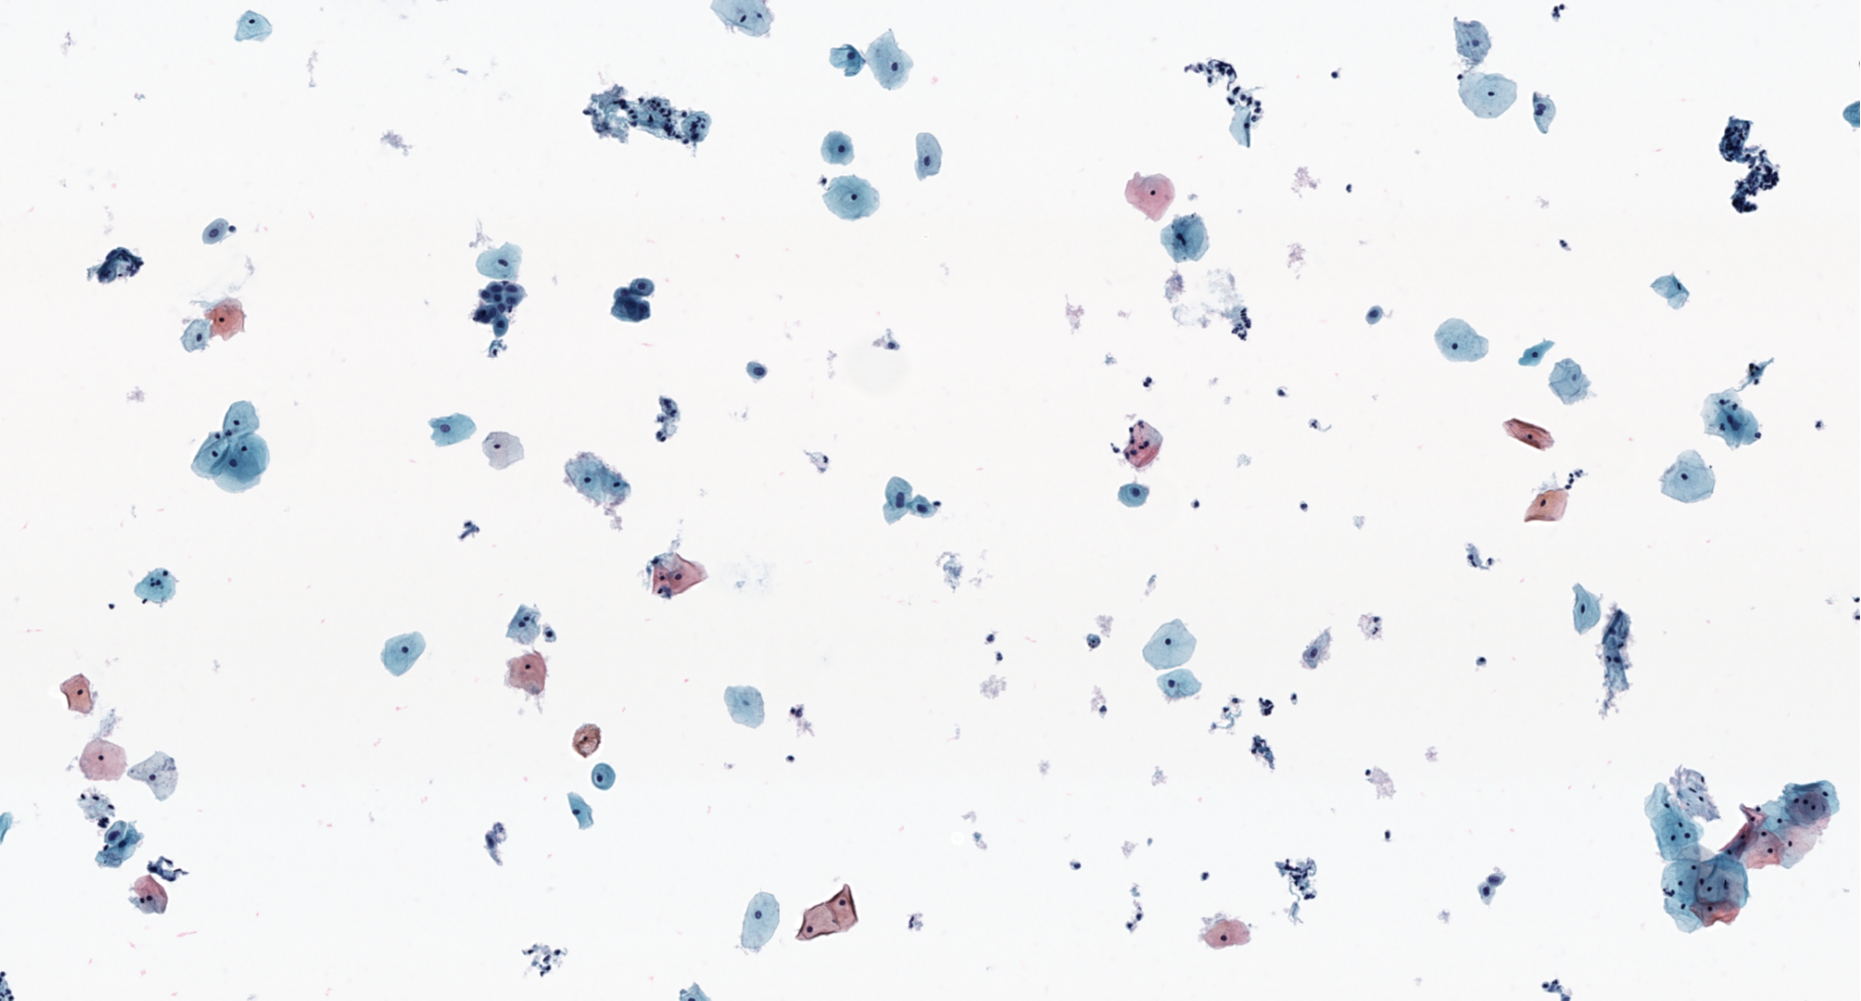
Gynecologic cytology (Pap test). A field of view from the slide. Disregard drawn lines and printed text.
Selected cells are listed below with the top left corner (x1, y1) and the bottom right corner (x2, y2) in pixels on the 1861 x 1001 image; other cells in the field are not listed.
1. Low-grade squamous intraepithelial lesion (LSIL): x1=64, y1=791, x2=191, y2=879
2. Parabasal cell(s): x1=586, y1=243, x2=746, y2=355